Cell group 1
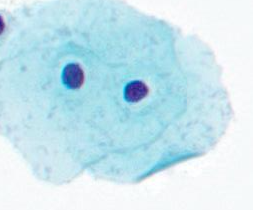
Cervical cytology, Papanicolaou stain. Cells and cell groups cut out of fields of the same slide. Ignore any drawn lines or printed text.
Interpretation: superficial squamous cell(s).
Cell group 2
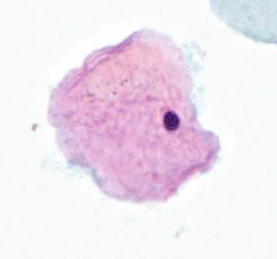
Seen here: superficial squamous cell(s) (category: normal cellular component).
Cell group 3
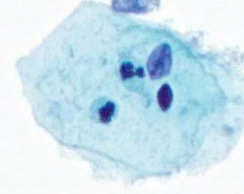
The finding here is superficial squamous cell(s).
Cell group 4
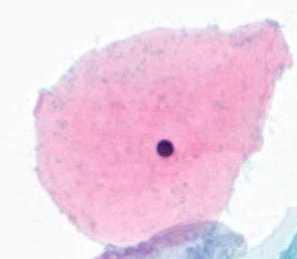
The finding here is superficial squamous cell(s).
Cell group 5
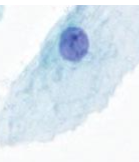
This shows intermediate squamous cell(s).
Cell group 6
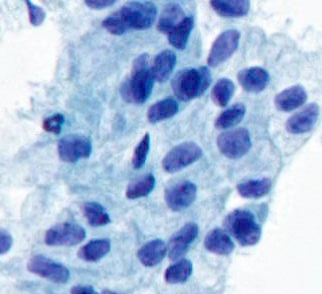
Endocervical glandular cell(s). Category: normal cellular component.
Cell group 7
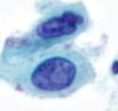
ASC-H.
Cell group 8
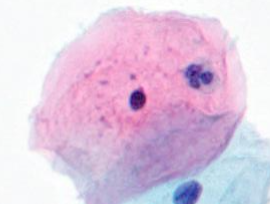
Read as superficial squamous cell(s).